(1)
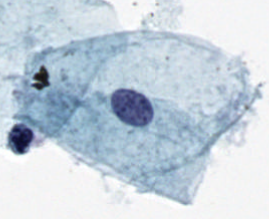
Papanicolaou-stained cervical cytology.
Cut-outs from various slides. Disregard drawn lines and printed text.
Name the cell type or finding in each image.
The finding here is intermediate squamous cell(s).
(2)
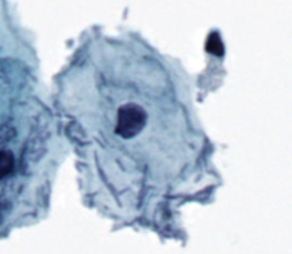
The finding here is intermediate squamous cell(s).